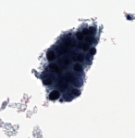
Cervical Pap test under the microscope.
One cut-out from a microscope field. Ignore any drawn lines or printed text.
HSIL.